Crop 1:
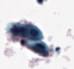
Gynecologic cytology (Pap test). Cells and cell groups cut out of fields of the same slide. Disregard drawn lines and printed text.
Read as parabasal cell(s).
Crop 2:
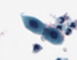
The finding here is squamous metaplasia.
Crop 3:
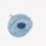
Parabasal cell(s).
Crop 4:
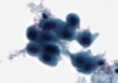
Squamous metaplasia. Category: non-neoplastic finding.
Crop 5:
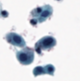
The finding here is basal cell(s).